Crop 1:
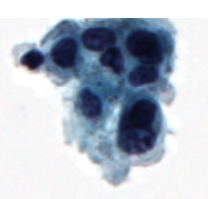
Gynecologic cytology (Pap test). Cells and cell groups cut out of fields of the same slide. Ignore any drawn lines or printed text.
Seen here: ASC-H (category: epithelial cell abnormality, squamous).
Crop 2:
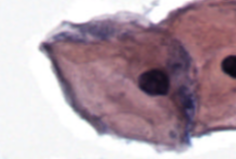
Superficial squamous cell(s).
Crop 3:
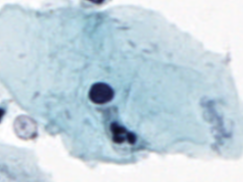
Superficial squamous cell(s).
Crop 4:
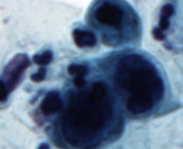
The finding here is ASC-H.
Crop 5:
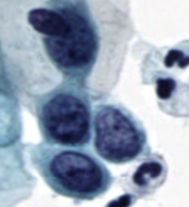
High-grade squamous intraepithelial lesion (HSIL).
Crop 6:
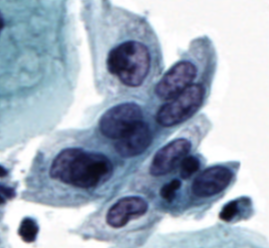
ASC-H.
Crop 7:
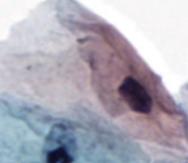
Interpretation: keratotic change.
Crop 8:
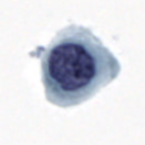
Seen here: ASC-H (category: epithelial cell abnormality, squamous).